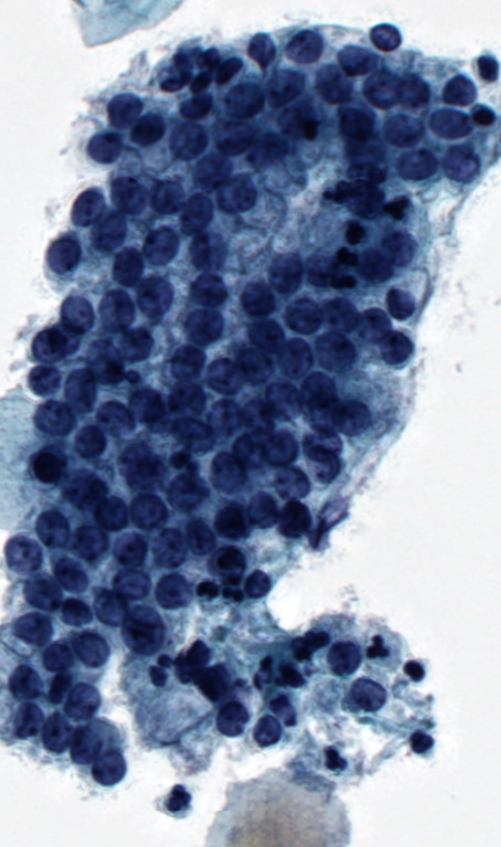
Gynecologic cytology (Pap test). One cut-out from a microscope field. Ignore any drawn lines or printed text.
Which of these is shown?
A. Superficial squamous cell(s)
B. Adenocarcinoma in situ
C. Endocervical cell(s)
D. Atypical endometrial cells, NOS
C. Endocervical cell(s)